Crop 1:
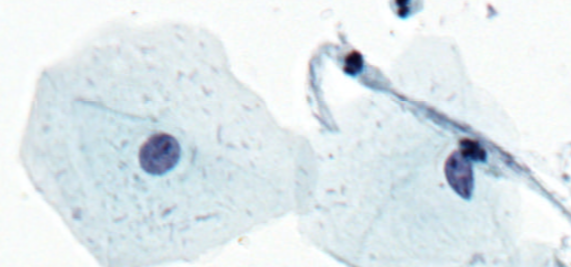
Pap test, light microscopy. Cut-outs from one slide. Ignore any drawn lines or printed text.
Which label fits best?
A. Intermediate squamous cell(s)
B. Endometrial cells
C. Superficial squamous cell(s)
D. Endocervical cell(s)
A. Intermediate squamous cell(s)
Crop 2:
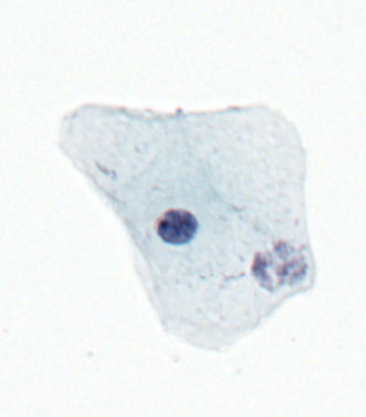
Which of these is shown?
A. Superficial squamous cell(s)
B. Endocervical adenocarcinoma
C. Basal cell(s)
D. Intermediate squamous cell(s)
D. Intermediate squamous cell(s)
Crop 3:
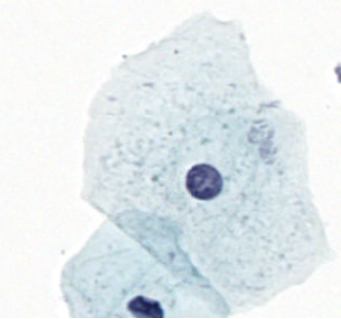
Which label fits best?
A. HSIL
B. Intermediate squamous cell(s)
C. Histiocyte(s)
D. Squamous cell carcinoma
B. Intermediate squamous cell(s)